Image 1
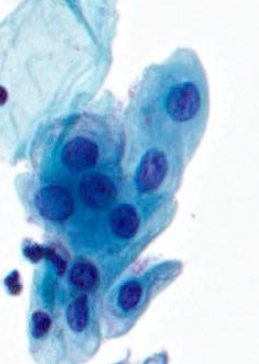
Papanicolaou-stained cervical cytology.
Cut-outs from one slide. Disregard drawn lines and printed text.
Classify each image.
Interpretation: squamous metaplasia.
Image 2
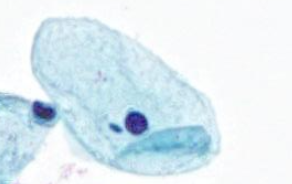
Read as superficial squamous cell(s).